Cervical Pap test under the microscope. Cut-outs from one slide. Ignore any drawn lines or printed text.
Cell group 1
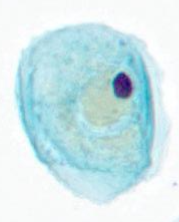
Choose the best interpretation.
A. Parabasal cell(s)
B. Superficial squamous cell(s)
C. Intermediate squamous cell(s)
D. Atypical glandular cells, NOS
B. Superficial squamous cell(s)
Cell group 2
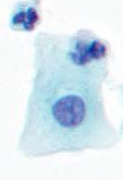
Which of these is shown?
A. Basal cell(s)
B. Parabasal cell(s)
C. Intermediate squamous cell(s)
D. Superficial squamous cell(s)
C. Intermediate squamous cell(s)